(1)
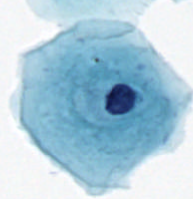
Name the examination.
Cervical Pap test under the microscope.
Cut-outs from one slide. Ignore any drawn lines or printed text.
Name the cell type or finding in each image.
The finding here is intermediate squamous cell(s).
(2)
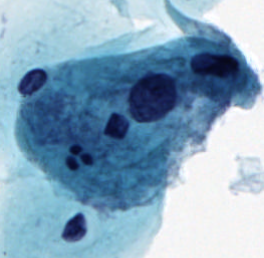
The finding here is intermediate squamous cell(s).
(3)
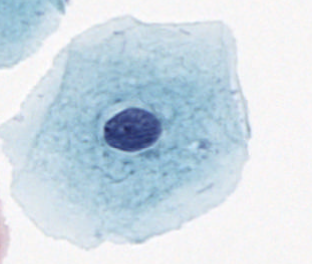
The finding here is squamous cell(s) with a perinuclear halo.
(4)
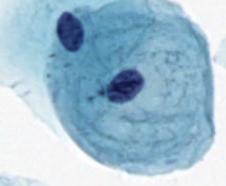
Seen here: intermediate squamous cell(s) (category: normal cellular component).
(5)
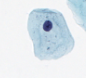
Intermediate squamous cell(s). Category: normal cellular component.
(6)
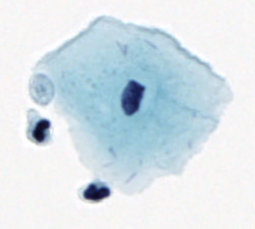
The finding here is intermediate squamous cell(s).
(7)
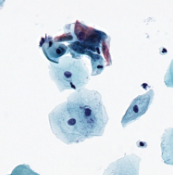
Read as intermediate squamous cell(s).
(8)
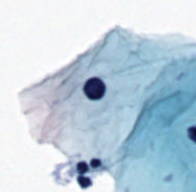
Read as superficial squamous cell(s).